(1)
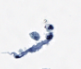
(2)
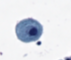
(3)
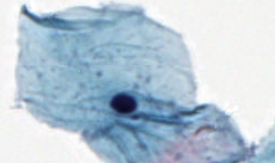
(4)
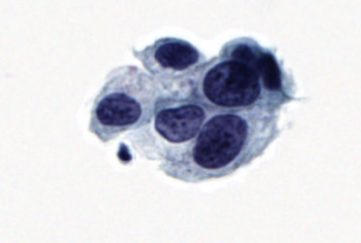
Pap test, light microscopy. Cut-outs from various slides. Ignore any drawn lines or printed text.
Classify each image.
Image 1: Trichomonas vaginalis
Image 2: squamous metaplasia
Image 3: intermediate squamous cell(s)
Image 4: atypical squamous cells, cannot exclude HSIL (ASC-H)